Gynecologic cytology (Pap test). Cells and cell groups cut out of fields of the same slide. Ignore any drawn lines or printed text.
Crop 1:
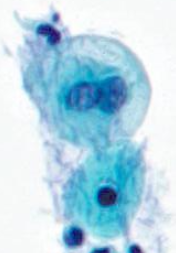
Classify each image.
Interpretation: squamous metaplasia.
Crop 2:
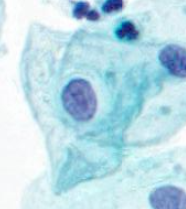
Intermediate squamous cell(s). Category: normal cellular component.
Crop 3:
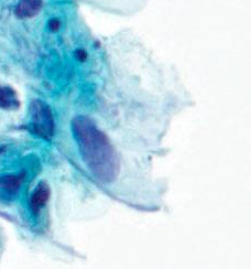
This shows squamous cell(s) with repair.
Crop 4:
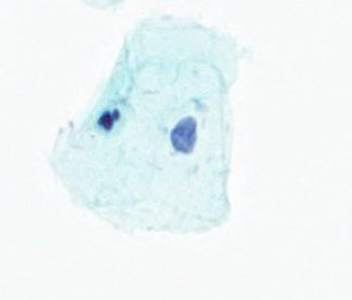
Read as superficial squamous cell(s).